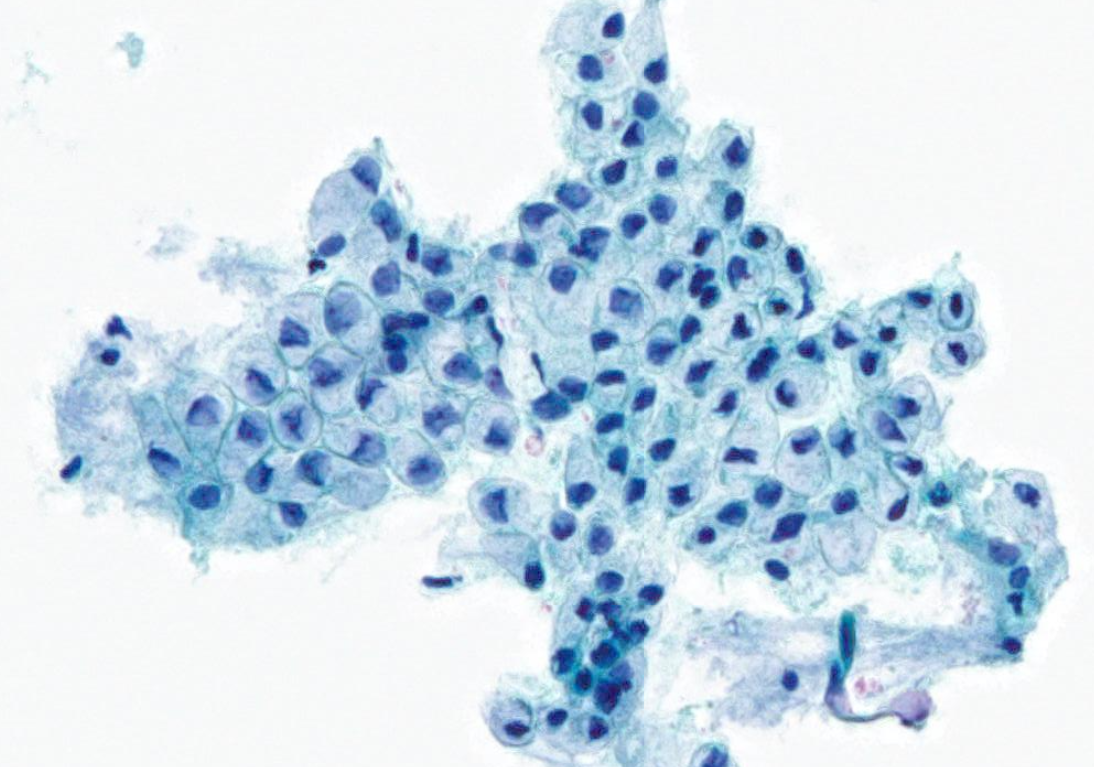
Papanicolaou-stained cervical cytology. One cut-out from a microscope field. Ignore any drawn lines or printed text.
This shows endocervical cell(s).